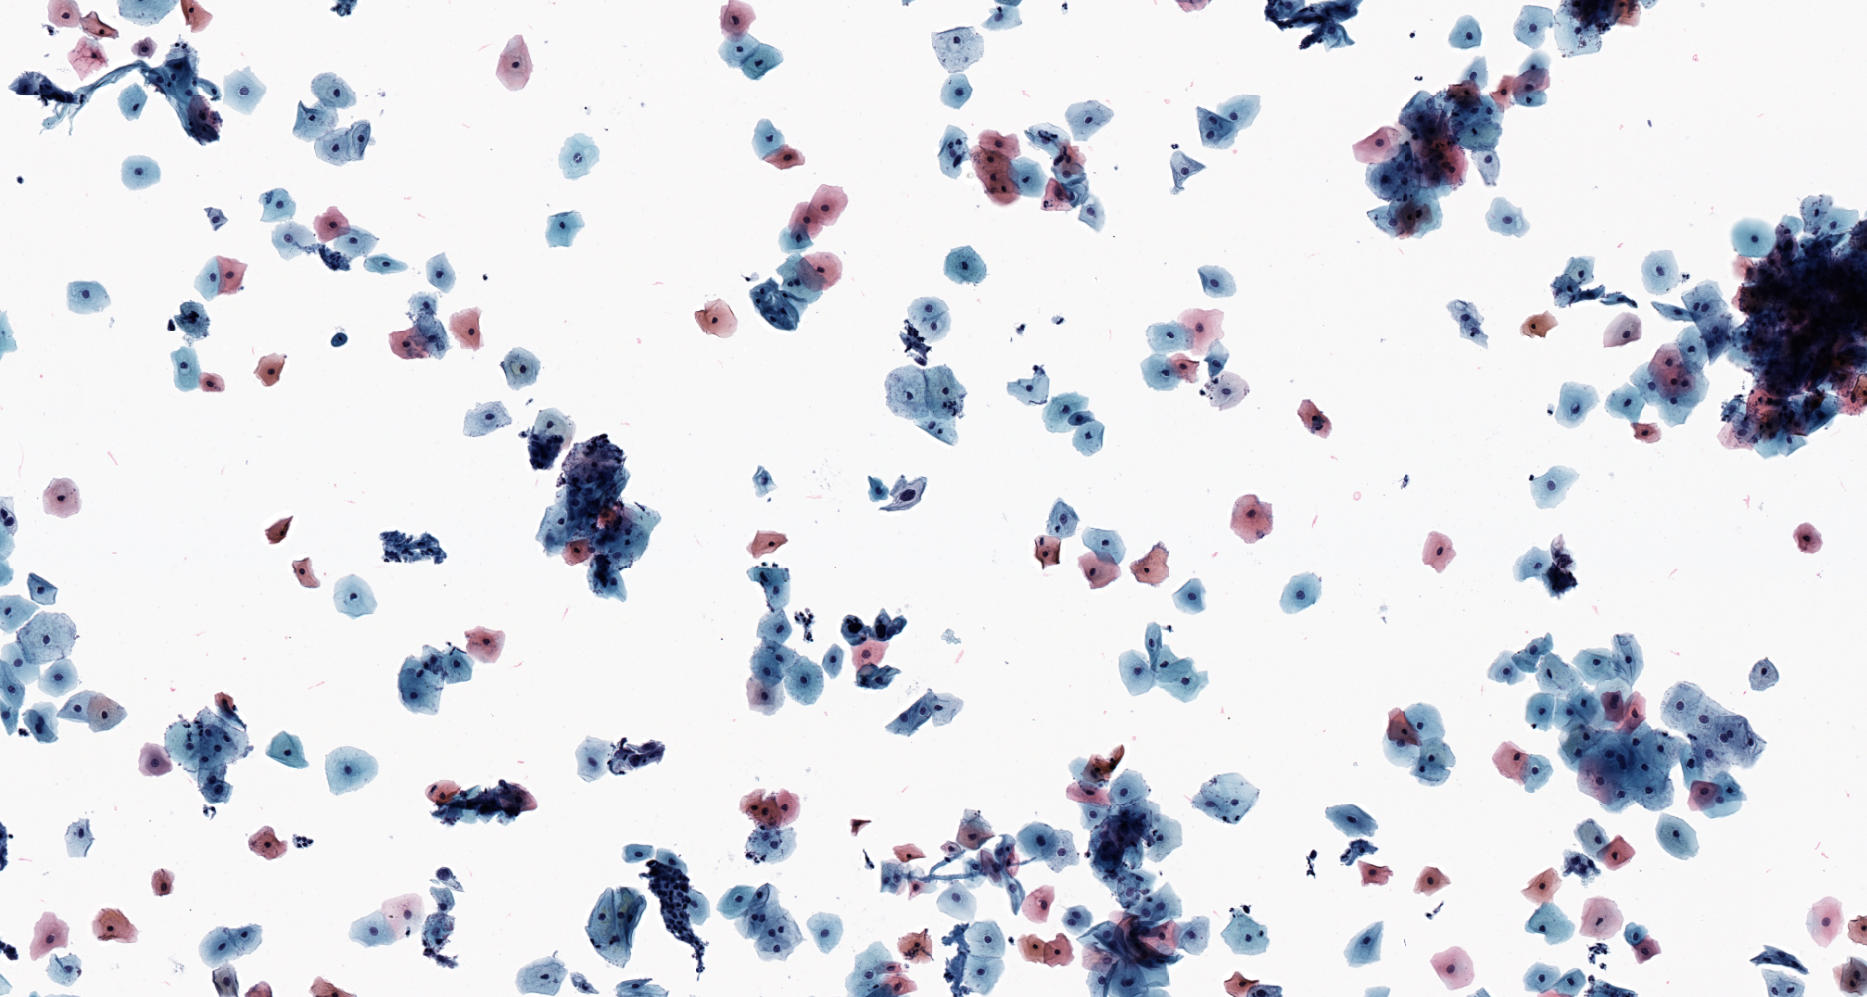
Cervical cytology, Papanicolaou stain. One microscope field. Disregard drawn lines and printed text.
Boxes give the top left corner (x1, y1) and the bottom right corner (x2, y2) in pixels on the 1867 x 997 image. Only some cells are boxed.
- x1=873, y1=460, x2=958, y2=531: LSIL